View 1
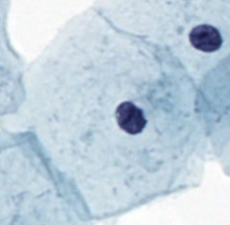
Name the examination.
Cervical cytology, Papanicolaou stain.
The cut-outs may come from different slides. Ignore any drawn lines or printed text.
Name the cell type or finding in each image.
This shows intermediate squamous cell(s).
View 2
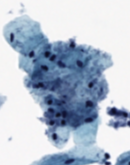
Read as Gardnerella vaginalis (shift in flora suggestive of bacterial vaginosis).
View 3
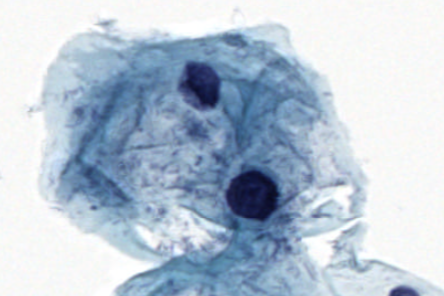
This shows ASC-US.
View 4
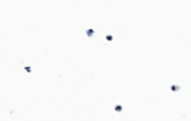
The finding here is polymorphonuclear neutrophil(s).